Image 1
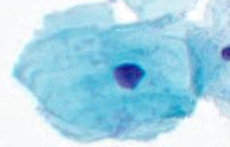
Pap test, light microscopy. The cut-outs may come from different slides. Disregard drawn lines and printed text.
Finding: intermediate squamous cell(s)
Category: normal cellular component
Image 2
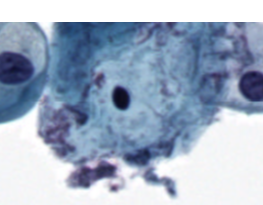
Finding: superficial squamous cell(s)
Category: normal cellular component
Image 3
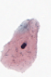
Finding: superficial squamous cell(s)
Category: normal cellular component